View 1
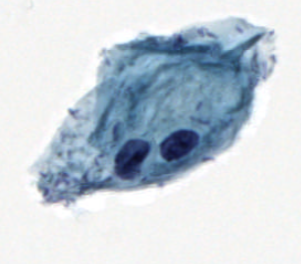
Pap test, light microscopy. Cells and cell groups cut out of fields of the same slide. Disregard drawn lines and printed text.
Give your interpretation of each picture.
Read as intermediate squamous cell(s).
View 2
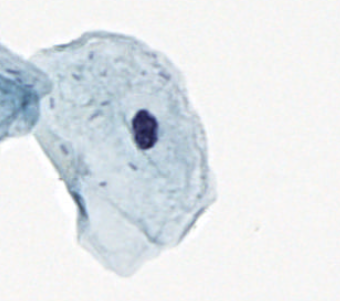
Interpretation: intermediate squamous cell(s).
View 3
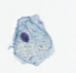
Intermediate squamous cell(s). Category: normal cellular component.
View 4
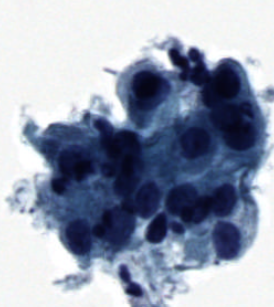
Read as parabasal cell(s).
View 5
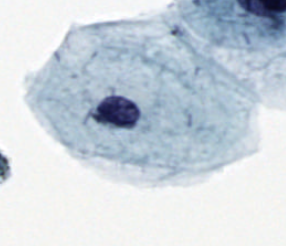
This shows intermediate squamous cell(s).
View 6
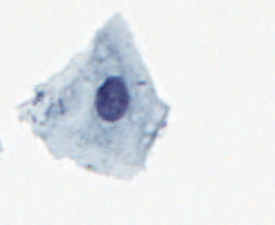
Intermediate squamous cell(s).
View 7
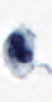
Read as polymorphonuclear neutrophil(s).
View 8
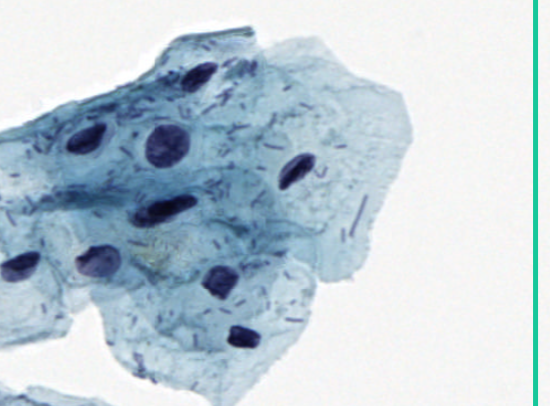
Intermediate squamous cell(s). Category: normal cellular component.